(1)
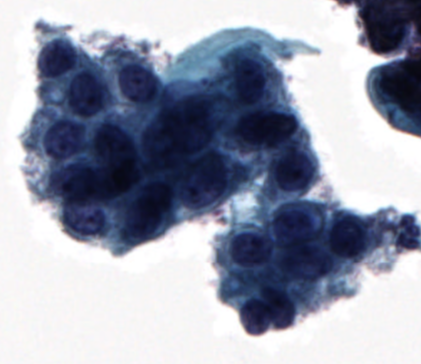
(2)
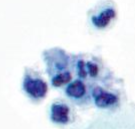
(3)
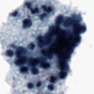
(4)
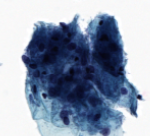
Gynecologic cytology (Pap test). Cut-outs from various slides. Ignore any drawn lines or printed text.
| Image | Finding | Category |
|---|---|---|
| 1 | endocervical cell(s) | normal cellular component |
| 2 | polymorphonuclear neutrophil(s) | - |
| 3 | endometrial cells with repair | non-neoplastic finding |
| 4 | squamous cell(s) with repair | non-neoplastic finding |